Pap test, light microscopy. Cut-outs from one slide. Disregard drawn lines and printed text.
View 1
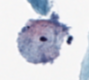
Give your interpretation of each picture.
Seen here: Gardnerella vaginalis (shift in flora suggestive of bacterial vaginosis) (category: organism).
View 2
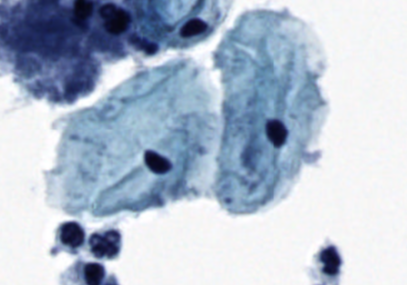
Superficial squamous cell(s).